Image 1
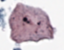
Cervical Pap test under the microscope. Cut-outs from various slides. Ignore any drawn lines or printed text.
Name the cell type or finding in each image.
The finding here is superficial squamous cell(s).
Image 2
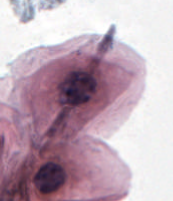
Intermediate squamous cell(s).